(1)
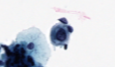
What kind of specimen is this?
Cervical Pap test under the microscope.
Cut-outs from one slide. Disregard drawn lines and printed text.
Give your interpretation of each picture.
Atypical squamous cells, cannot exclude HSIL (ASC-H). Category: epithelial cell abnormality, squamous.
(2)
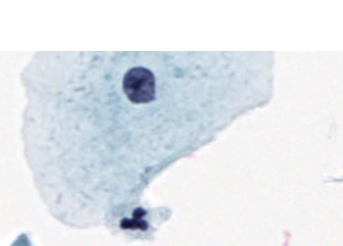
This shows intermediate squamous cell(s).
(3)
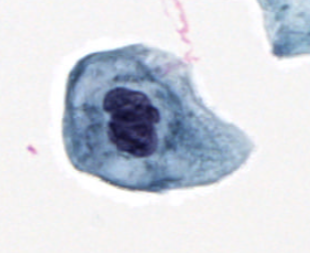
Read as ASC-US.
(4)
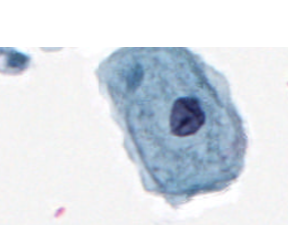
Seen here: intermediate squamous cell(s) (category: normal cellular component).
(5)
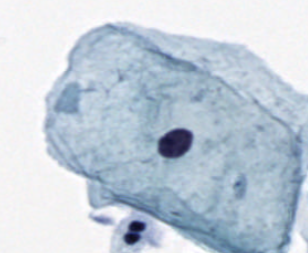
Seen here: intermediate squamous cell(s) (category: normal cellular component).